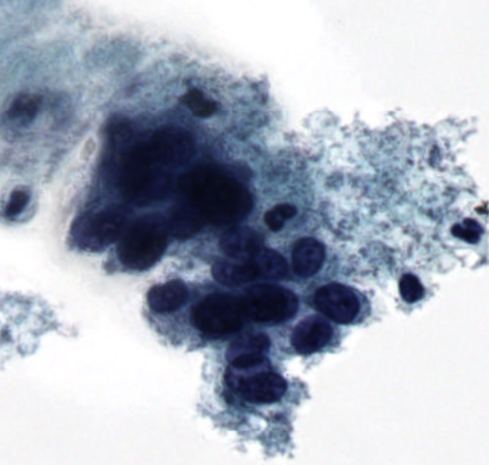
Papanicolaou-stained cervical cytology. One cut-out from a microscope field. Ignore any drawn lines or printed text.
This shows atypical endocervical cells, not otherwise specified.